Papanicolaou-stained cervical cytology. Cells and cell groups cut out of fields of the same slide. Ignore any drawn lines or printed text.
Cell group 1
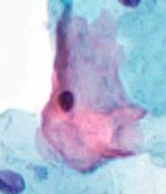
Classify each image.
Seen here: superficial squamous cell(s) (category: normal cellular component).
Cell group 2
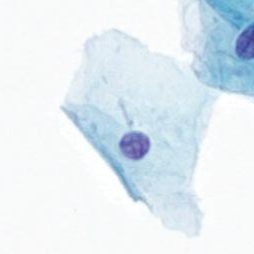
Intermediate squamous cell(s). Category: normal cellular component.
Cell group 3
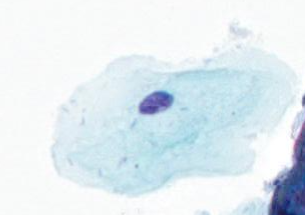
The finding here is intermediate squamous cell(s).
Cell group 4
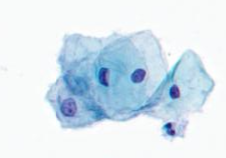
Intermediate squamous cell(s). Category: normal cellular component.
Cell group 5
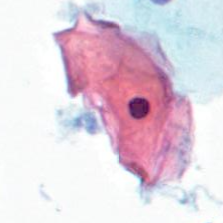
Seen here: superficial squamous cell(s) (category: normal cellular component).
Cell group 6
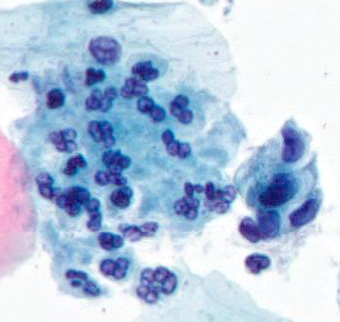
This shows neutrophil(s).
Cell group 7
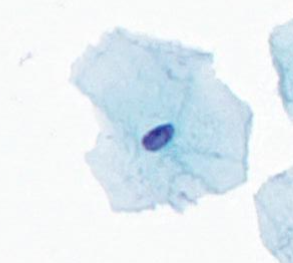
The finding here is intermediate squamous cell(s).
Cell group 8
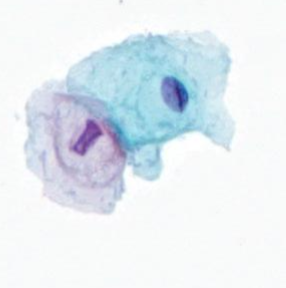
Intermediate squamous cell(s).